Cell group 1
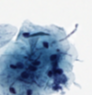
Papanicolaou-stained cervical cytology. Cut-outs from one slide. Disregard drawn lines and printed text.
Finding: fungal organisms morphologically consistent with Candida spp.
Category: organism
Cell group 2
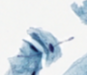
Finding: fungal organisms morphologically consistent with Candida spp.
Category: organism
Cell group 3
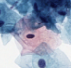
Finding: superficial squamous cell(s)
Category: normal cellular component
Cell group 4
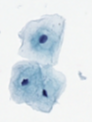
Finding: superficial squamous cell(s)
Category: normal cellular component
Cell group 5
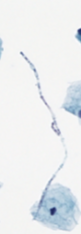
Finding: fungal organisms morphologically consistent with Candida spp.
Category: organism